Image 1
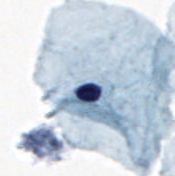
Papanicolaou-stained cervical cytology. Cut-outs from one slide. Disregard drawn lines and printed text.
Finding: superficial squamous cell(s)
Category: normal cellular component
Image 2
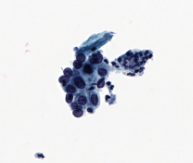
Finding: HSIL
Category: epithelial cell abnormality, squamous
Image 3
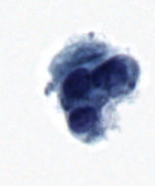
Finding: HSIL
Category: epithelial cell abnormality, squamous
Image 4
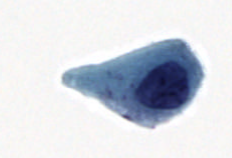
Finding: low-grade squamous intraepithelial lesion (LSIL)
Category: epithelial cell abnormality, squamous